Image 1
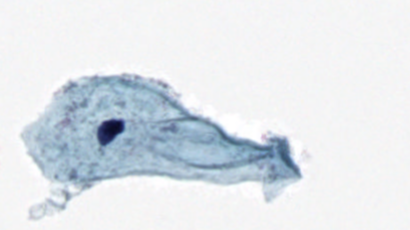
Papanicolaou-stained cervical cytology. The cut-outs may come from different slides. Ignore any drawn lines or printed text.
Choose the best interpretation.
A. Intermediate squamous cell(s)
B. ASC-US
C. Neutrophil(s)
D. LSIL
A. Intermediate squamous cell(s)
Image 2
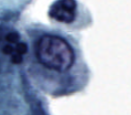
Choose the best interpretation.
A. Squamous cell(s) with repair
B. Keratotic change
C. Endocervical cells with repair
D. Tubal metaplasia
A. Squamous cell(s) with repair
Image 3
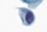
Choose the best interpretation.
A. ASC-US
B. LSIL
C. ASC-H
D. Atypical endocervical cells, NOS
C. ASC-H